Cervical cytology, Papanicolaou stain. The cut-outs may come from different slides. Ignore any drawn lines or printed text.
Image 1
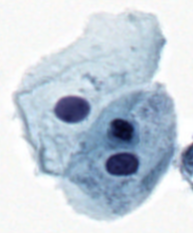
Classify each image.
The finding here is intermediate squamous cell(s).
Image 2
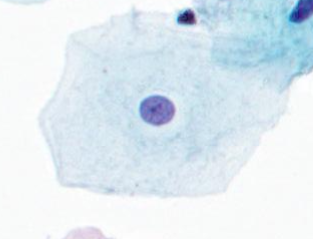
Interpretation: intermediate squamous cell(s).
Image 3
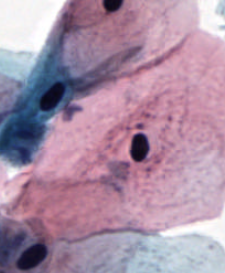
Seen here: superficial squamous cell(s) (category: normal cellular component).